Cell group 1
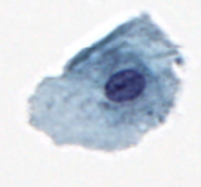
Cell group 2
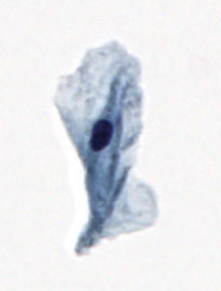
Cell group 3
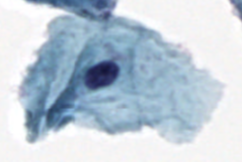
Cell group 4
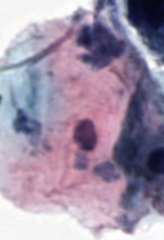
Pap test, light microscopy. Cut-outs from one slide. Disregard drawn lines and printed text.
{"cell_group_1": "intermediate squamous cell(s)", "cell_group_2": "superficial squamous cell(s)", "cell_group_3": "intermediate squamous cell(s)", "cell_group_4": "superficial squamous cell(s)"}